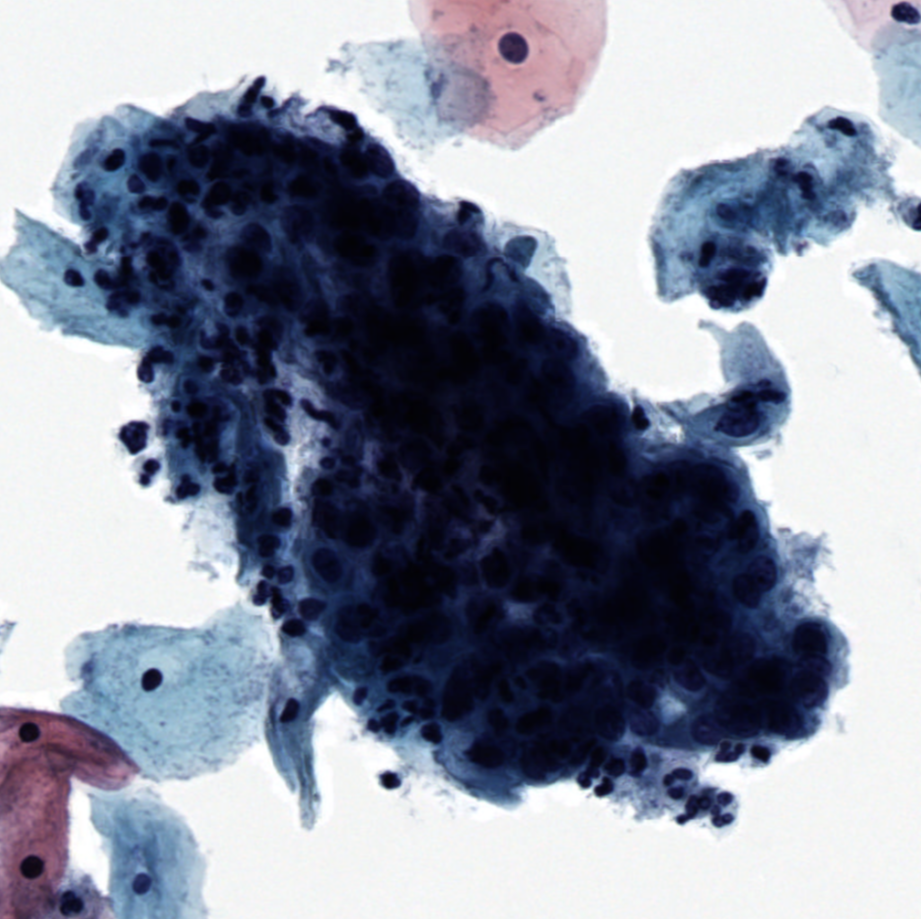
Cervical cytology, Papanicolaou stain.
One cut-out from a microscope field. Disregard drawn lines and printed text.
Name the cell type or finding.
This shows endocervical glandular cell(s).